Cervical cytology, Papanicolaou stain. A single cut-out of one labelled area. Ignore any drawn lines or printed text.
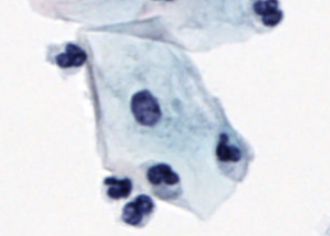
Finding: intermediate squamous cell(s)
Category: normal cellular component